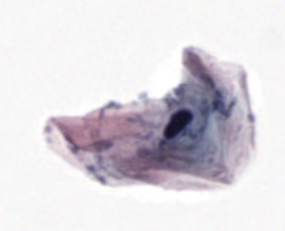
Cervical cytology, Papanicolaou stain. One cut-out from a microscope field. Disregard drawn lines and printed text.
This shows superficial squamous cell(s).